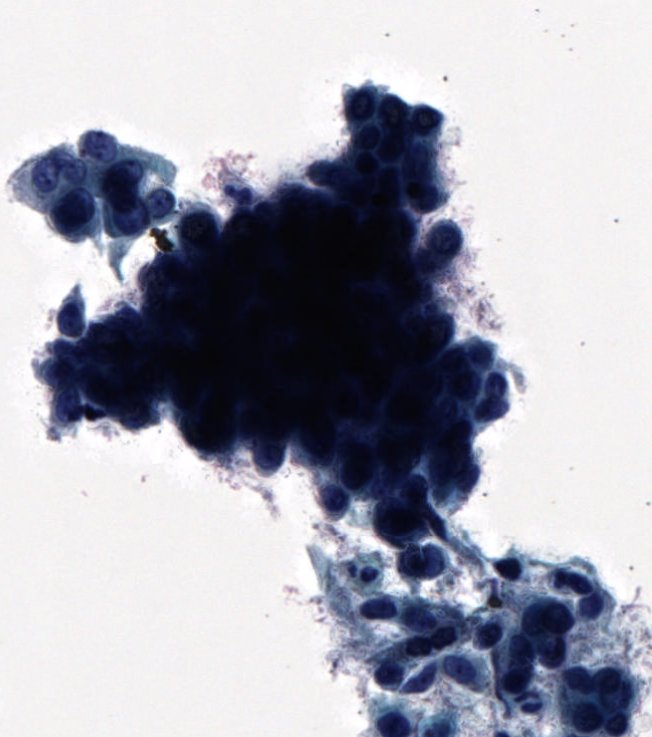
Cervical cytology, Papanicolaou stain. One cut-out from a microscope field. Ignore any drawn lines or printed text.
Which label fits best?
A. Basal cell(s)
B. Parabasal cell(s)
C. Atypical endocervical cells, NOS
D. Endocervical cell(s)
A. Basal cell(s)